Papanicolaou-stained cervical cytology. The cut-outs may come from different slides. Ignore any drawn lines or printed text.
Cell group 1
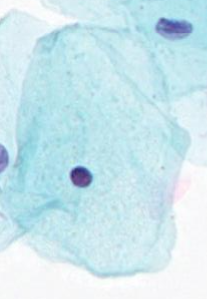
Seen here: superficial squamous cell(s) (category: normal cellular component).
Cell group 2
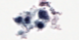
Neutrophil(s).
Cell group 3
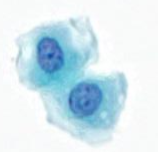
This shows parabasal cell(s).
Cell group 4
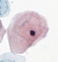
Superficial squamous cell(s). Category: normal cellular component.
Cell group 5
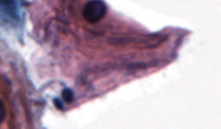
The finding here is superficial squamous cell(s).
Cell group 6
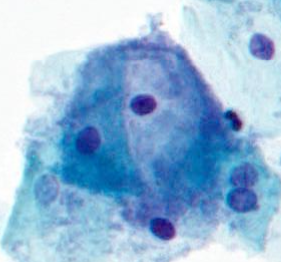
Gardnerella vaginalis (shift in flora suggestive of bacterial vaginosis).